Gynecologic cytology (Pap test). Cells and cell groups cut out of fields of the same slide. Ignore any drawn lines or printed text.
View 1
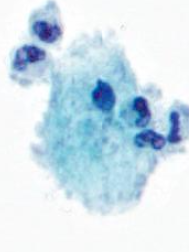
{"finding": "superficial squamous cell(s)", "category": "normal cellular component"}
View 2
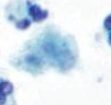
{"finding": "Trichomonas vaginalis", "category": "organism"}
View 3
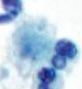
{"finding": "Trichomonas vaginalis", "category": "organism"}
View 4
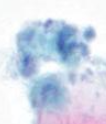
{"finding": "Trichomonas vaginalis", "category": "organism"}
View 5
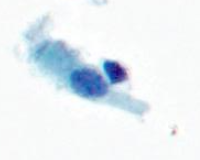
{"finding": "endocervical cell(s)", "category": "normal cellular component"}
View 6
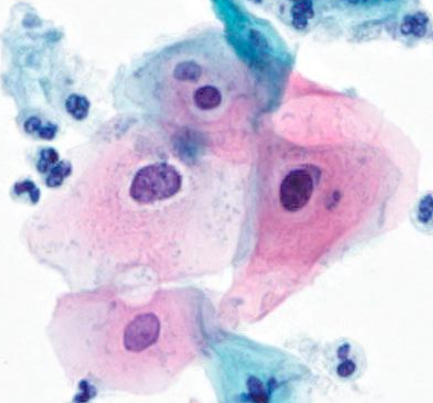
{"finding": "LSIL", "category": "epithelial cell abnormality, squamous"}
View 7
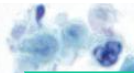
{"finding": "Trichomonas vaginalis", "category": "organism"}
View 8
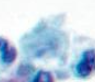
{"finding": "Trichomonas vaginalis", "category": "organism"}